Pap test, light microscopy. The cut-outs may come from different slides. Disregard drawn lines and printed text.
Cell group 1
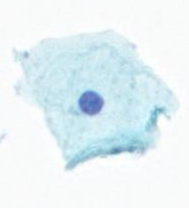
The finding here is intermediate squamous cell(s).
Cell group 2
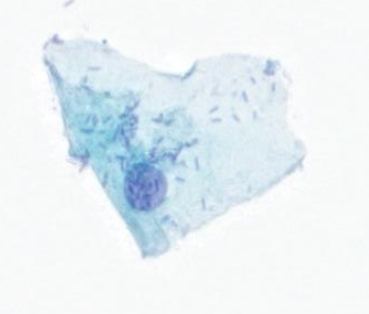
Read as intermediate squamous cell(s).
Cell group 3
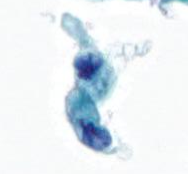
Endocervical cell(s).
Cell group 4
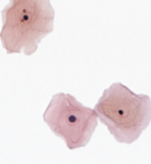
Interpretation: superficial squamous cell(s).
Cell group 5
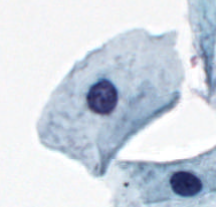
Read as intermediate squamous cell(s).
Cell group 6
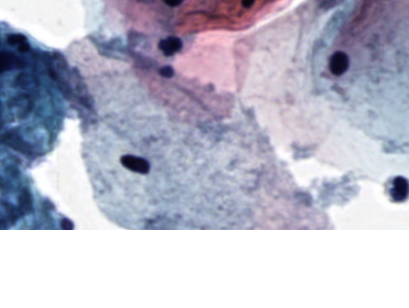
The finding here is Gardnerella vaginalis.